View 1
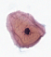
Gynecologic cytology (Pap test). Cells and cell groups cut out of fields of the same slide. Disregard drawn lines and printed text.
Read as superficial squamous cell(s).
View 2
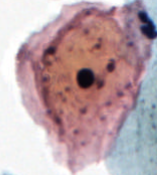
This shows superficial squamous cell(s).
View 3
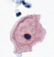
Read as superficial squamous cell(s).
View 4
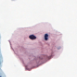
This shows superficial squamous cell(s).
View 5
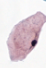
The finding here is superficial squamous cell(s).